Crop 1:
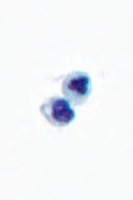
Gynecologic cytology (Pap test).
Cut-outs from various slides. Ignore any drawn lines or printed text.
Finding: polymorphonuclear neutrophil(s)
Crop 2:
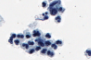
Finding: polymorphonuclear neutrophil(s)
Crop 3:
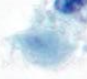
Finding: Trichomonas vaginalis
Category: organism
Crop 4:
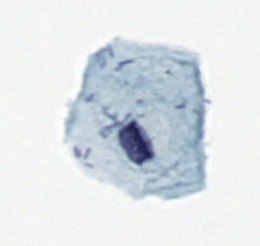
Finding: intermediate squamous cell(s)
Category: normal cellular component
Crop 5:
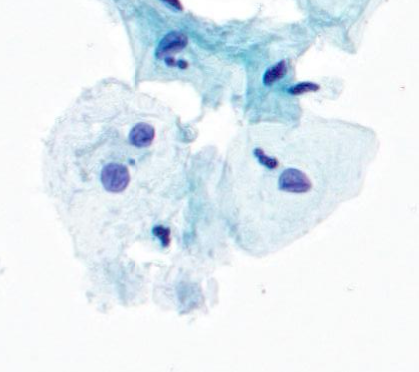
Finding: intermediate squamous cell(s)
Category: normal cellular component
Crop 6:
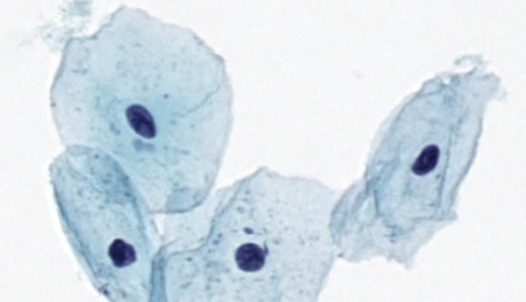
Finding: intermediate squamous cell(s)
Category: normal cellular component